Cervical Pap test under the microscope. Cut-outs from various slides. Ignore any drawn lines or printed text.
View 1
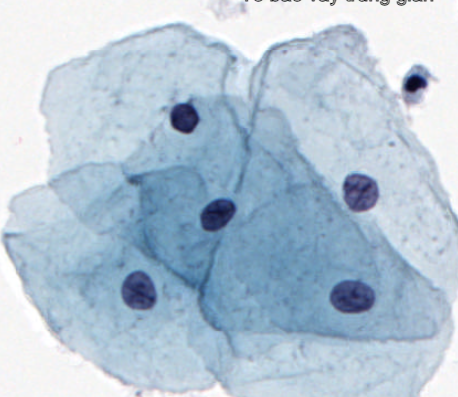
Finding: intermediate squamous cell(s)
Category: normal cellular component
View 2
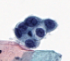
Finding: high-grade squamous intraepithelial lesion (HSIL)
Category: epithelial cell abnormality, squamous
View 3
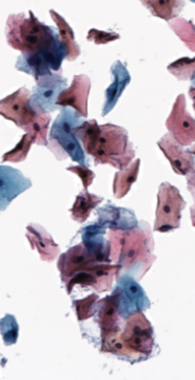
Finding: superficial squamous cell(s)
Category: normal cellular component
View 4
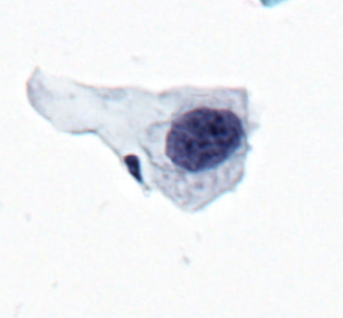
Finding: atypical squamous cells, cannot exclude HSIL (ASC-H)
Category: epithelial cell abnormality, squamous
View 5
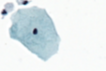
Finding: superficial squamous cell(s)
Category: normal cellular component
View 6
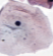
Finding: superficial squamous cell(s)
Category: normal cellular component
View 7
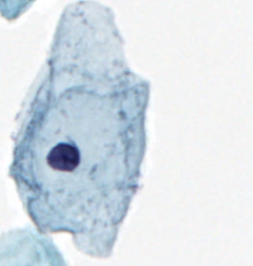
Finding: intermediate squamous cell(s)
Category: normal cellular component
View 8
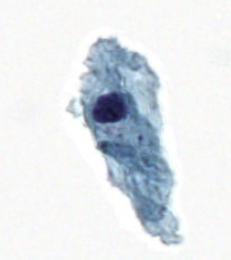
Finding: intermediate squamous cell(s)
Category: normal cellular component